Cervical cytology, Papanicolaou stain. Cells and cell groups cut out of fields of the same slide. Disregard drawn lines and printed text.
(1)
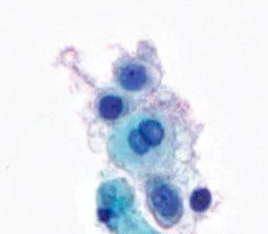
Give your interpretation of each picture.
HSIL.
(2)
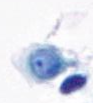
The finding here is HSIL.
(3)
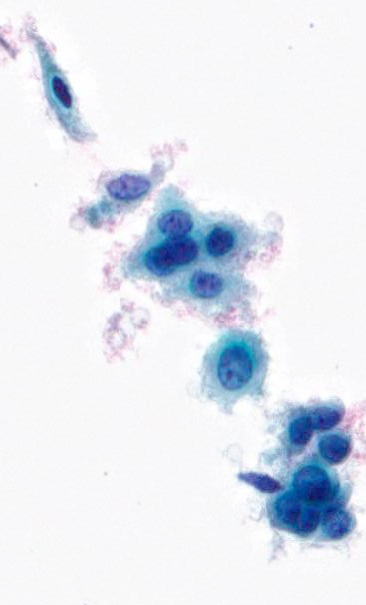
This shows HSIL.
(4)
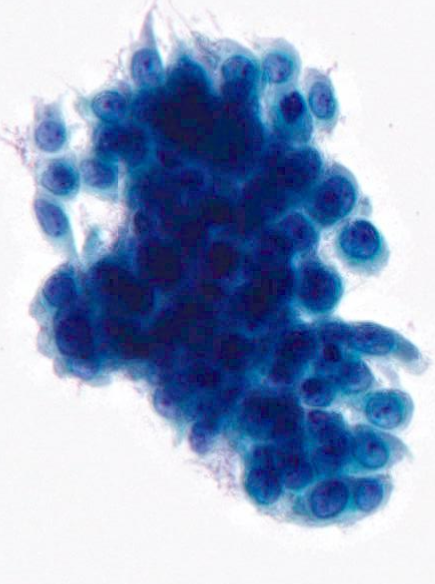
Seen here: HSIL (category: epithelial cell abnormality, squamous).